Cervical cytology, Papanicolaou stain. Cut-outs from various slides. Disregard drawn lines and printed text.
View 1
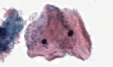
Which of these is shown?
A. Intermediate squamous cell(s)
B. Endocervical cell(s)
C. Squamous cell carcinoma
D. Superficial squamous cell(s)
D. Superficial squamous cell(s)
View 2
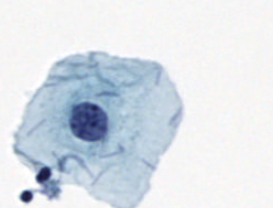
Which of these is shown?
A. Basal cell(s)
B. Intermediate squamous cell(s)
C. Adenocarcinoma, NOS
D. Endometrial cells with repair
B. Intermediate squamous cell(s)
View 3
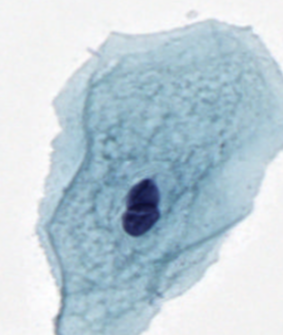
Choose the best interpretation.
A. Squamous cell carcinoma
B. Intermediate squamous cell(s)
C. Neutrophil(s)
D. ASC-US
B. Intermediate squamous cell(s)